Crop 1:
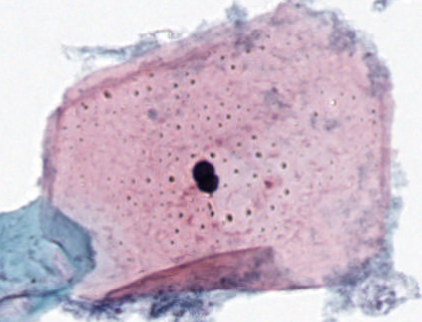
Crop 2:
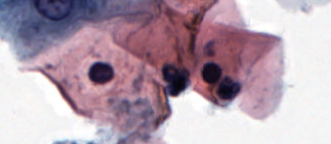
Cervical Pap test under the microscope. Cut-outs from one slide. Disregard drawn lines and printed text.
Crop 1: superficial squamous cell(s)
Crop 2: superficial squamous cell(s)